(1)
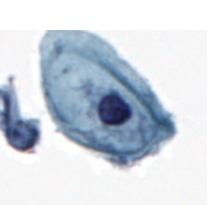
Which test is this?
Cervical Pap test under the microscope.
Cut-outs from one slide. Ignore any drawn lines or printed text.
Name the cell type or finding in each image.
ASC-US.
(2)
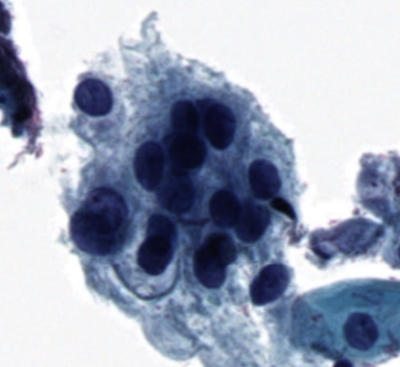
Interpretation: ASC-H.
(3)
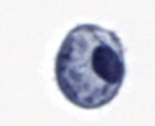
Parabasal cell(s). Category: normal cellular component.
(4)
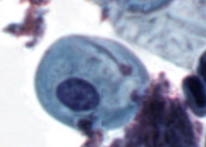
Seen here: squamous metaplasia (category: non-neoplastic finding).
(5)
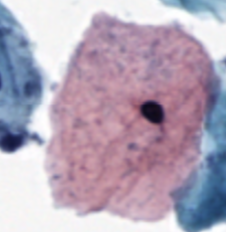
Interpretation: superficial squamous cell(s).